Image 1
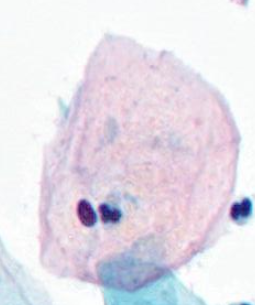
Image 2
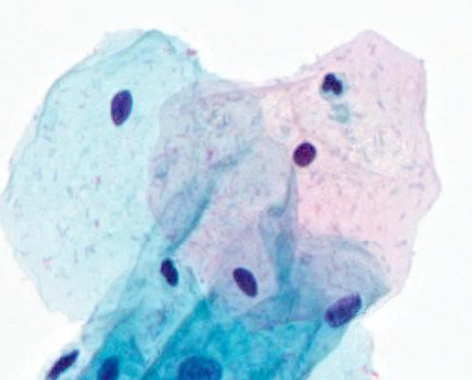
Cervical cytology, Papanicolaou stain.
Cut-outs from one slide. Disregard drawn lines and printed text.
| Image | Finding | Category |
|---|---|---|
| 1 | superficial squamous cell(s) | normal cellular component |
| 2 | superficial squamous cell(s) | normal cellular component |